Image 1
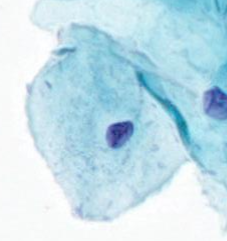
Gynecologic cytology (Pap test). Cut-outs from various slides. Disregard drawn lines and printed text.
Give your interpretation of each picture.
Interpretation: intermediate squamous cell(s).
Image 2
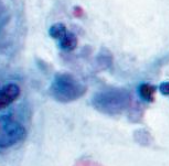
Trichomonas vaginalis.